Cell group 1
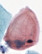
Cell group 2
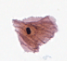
Cervical cytology, Papanicolaou stain.
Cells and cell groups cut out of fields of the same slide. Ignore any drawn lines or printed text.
Cell group 1: superficial squamous cell(s)
Cell group 2: superficial squamous cell(s)